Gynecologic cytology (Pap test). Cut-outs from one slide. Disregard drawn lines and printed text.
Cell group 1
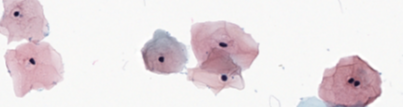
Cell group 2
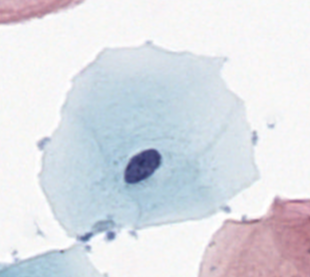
Cell group 1: superficial squamous cell(s)
Cell group 2: intermediate squamous cell(s)